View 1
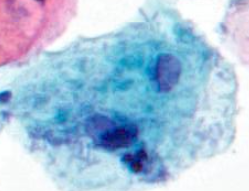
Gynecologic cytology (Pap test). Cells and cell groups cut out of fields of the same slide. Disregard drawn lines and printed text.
Seen here: Gardnerella vaginalis (category: organism).
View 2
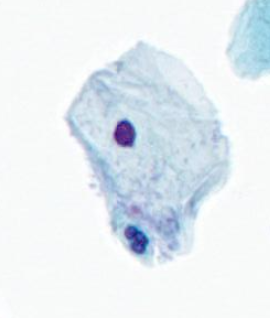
Superficial squamous cell(s).
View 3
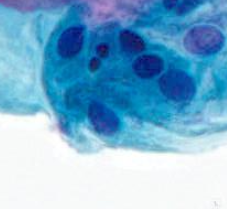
Atypical squamous cells, cannot exclude HSIL (ASC-H). Category: epithelial cell abnormality, squamous.
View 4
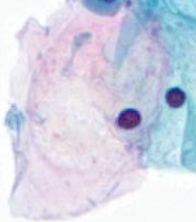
The finding here is superficial squamous cell(s).
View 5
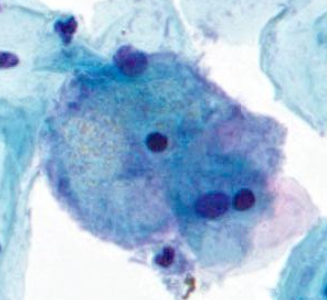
Seen here: Gardnerella vaginalis (category: organism).
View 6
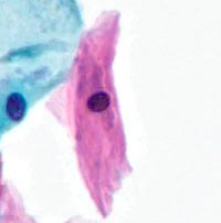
The finding here is superficial squamous cell(s).
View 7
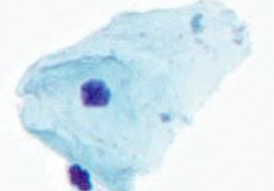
The finding here is superficial squamous cell(s).
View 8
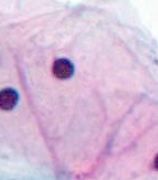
The finding here is superficial squamous cell(s).